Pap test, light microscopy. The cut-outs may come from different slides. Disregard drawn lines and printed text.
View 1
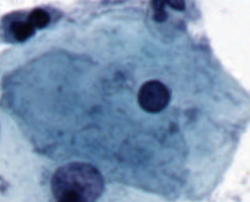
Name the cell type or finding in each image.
Seen here: superficial squamous cell(s) (category: normal cellular component).
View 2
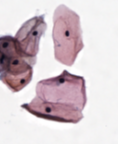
Superficial squamous cell(s). Category: normal cellular component.
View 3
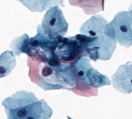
Read as LSIL.
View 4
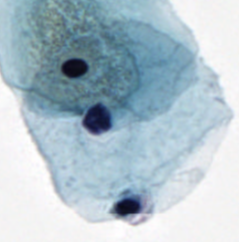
Read as superficial squamous cell(s).
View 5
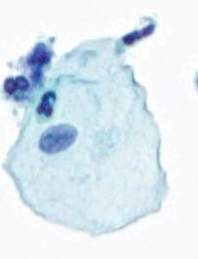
Interpretation: intermediate squamous cell(s).
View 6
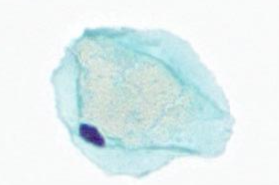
Interpretation: superficial squamous cell(s).
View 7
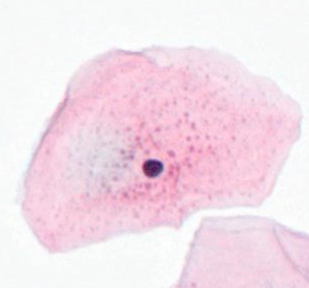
Read as superficial squamous cell(s).
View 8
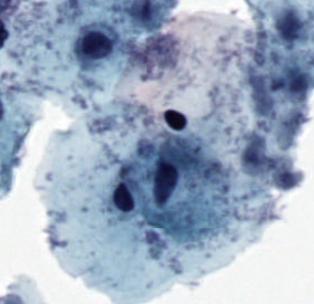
Read as Trichomonas vaginalis.